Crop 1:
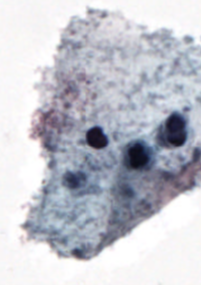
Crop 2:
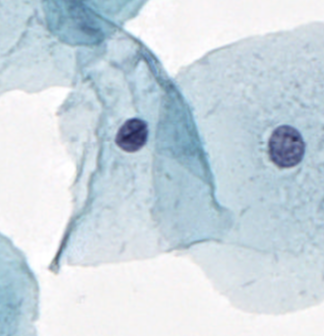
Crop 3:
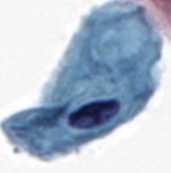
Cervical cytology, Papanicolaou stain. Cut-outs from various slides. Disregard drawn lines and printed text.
{"crop_1": "superficial squamous cell(s)", "crop_2": "intermediate squamous cell(s)", "crop_3": "superficial squamous cell(s)"}